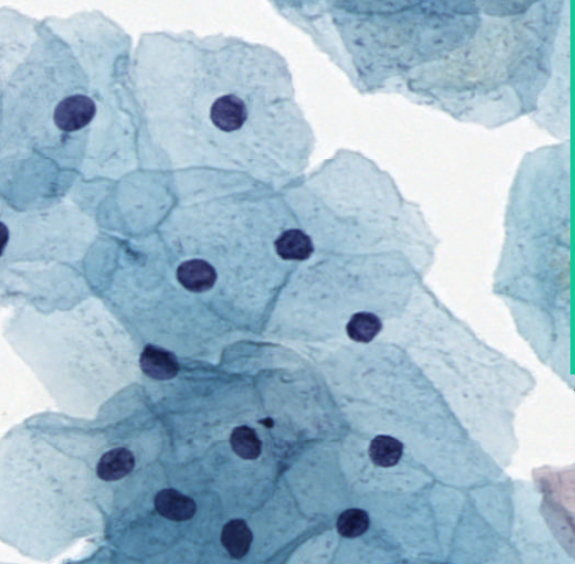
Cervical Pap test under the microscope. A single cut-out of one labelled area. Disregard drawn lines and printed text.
{"finding": "intermediate squamous cell(s)", "category": "normal cellular component"}